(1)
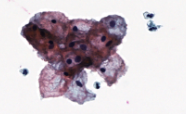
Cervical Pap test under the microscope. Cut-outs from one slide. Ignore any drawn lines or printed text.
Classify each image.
Keratotic change. Category: non-neoplastic finding.
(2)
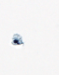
Interpretation: neutrophil(s).
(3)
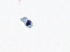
This shows neutrophil(s).
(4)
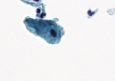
Read as squamous metaplasia.
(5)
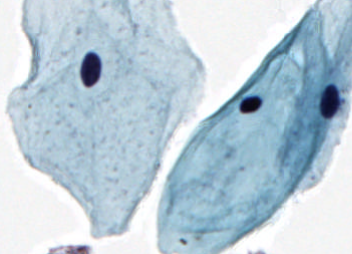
Seen here: intermediate squamous cell(s) (category: normal cellular component).
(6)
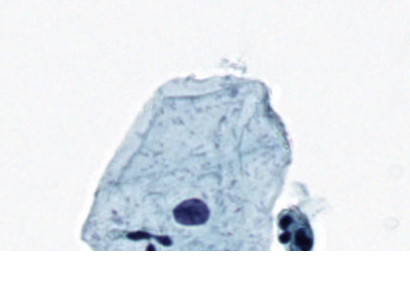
The finding here is intermediate squamous cell(s).